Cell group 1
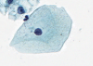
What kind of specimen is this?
Papanicolaou-stained cervical cytology.
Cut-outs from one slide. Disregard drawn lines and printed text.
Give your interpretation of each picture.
Interpretation: intermediate squamous cell(s).
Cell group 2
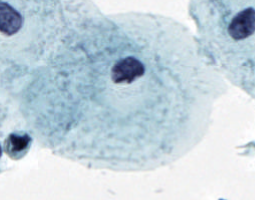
Seen here: intermediate squamous cell(s) (category: normal cellular component).
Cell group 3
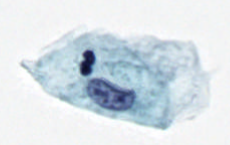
Intermediate squamous cell(s).
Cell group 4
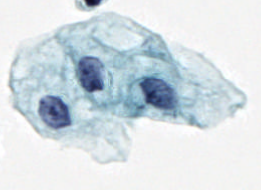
Intermediate squamous cell(s).
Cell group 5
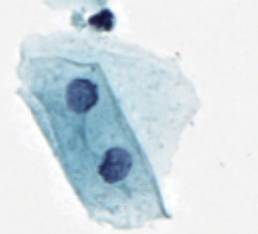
The finding here is intermediate squamous cell(s).
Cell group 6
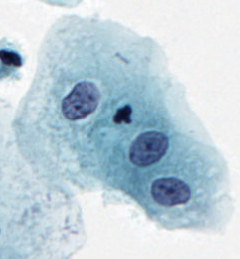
The finding here is intermediate squamous cell(s).